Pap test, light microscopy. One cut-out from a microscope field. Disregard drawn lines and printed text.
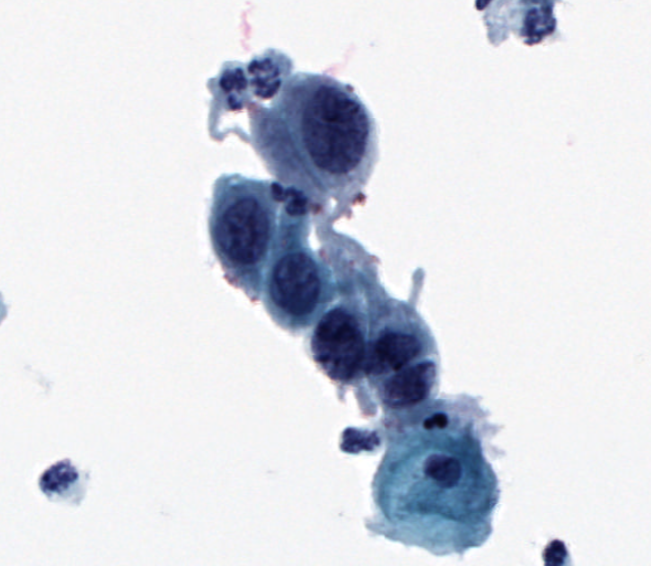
{"finding": "ASC-H", "category": "epithelial cell abnormality, squamous"}